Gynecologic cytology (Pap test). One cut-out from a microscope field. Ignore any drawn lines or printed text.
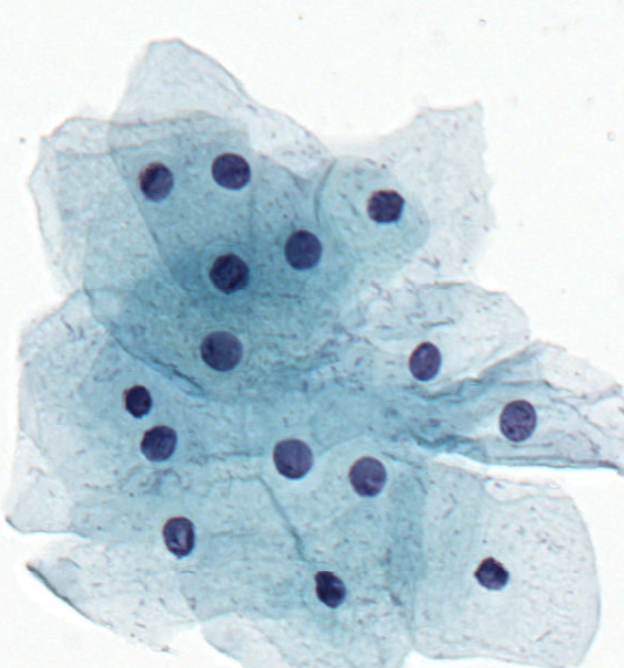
This shows intermediate squamous cell(s).